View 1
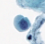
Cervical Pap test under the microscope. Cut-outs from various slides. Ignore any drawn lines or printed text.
Parabasal cell(s). Category: normal cellular component.
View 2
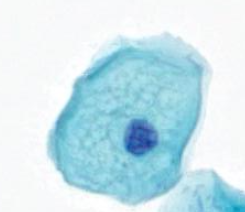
Intermediate squamous cell(s).
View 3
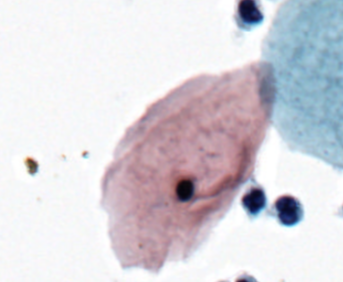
Interpretation: superficial squamous cell(s).
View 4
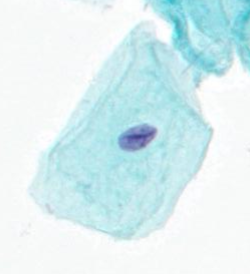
Intermediate squamous cell(s).
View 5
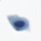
Interpretation: squamous metaplasia.
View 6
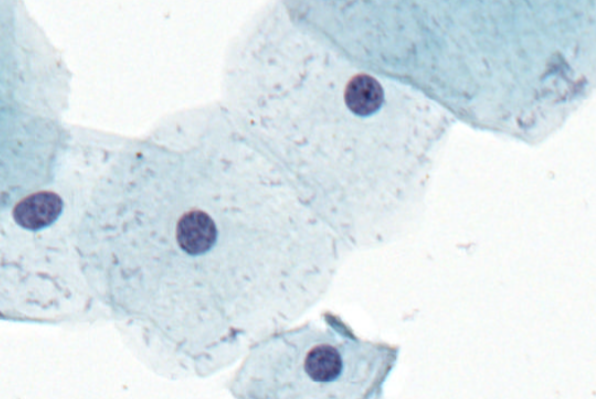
Seen here: intermediate squamous cell(s) (category: normal cellular component).